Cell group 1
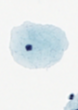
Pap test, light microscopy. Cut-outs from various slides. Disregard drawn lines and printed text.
Finding: superficial squamous cell(s)
Category: normal cellular component
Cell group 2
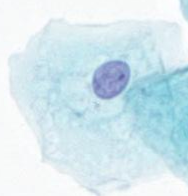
Finding: intermediate squamous cell(s)
Category: normal cellular component
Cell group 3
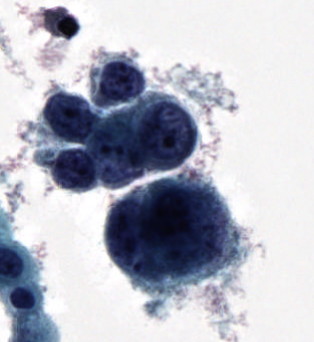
Finding: adenocarcinoma, not otherwise specified
Category: epithelial cell abnormality, glandular
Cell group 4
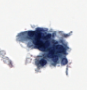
Finding: HSIL
Category: epithelial cell abnormality, squamous
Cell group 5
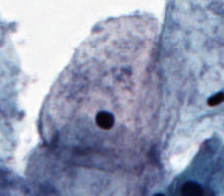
Finding: Gardnerella vaginalis
Category: organism